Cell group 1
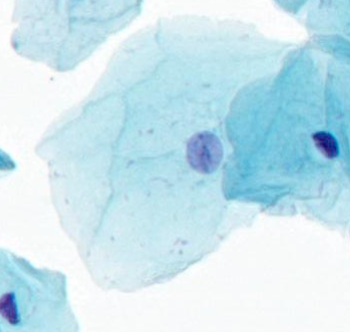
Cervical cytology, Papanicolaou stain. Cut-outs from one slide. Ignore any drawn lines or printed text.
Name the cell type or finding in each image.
Intermediate squamous cell(s). Category: normal cellular component.
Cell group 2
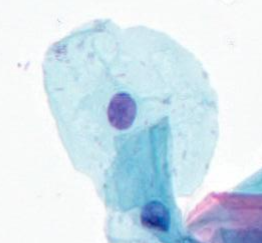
Read as intermediate squamous cell(s).
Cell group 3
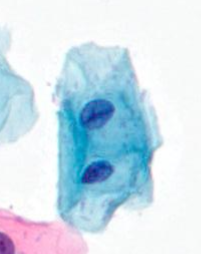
Intermediate squamous cell(s). Category: normal cellular component.
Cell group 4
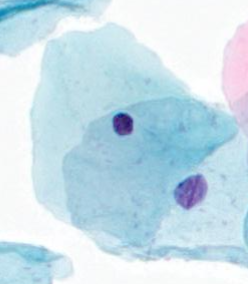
This shows intermediate squamous cell(s).
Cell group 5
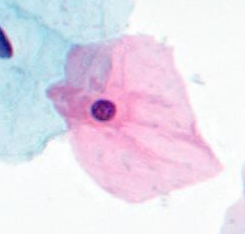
Read as superficial squamous cell(s).